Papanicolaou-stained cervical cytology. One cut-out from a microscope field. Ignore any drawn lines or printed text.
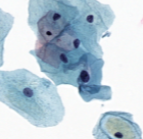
{"finding": "intermediate squamous cell(s)", "category": "normal cellular component"}